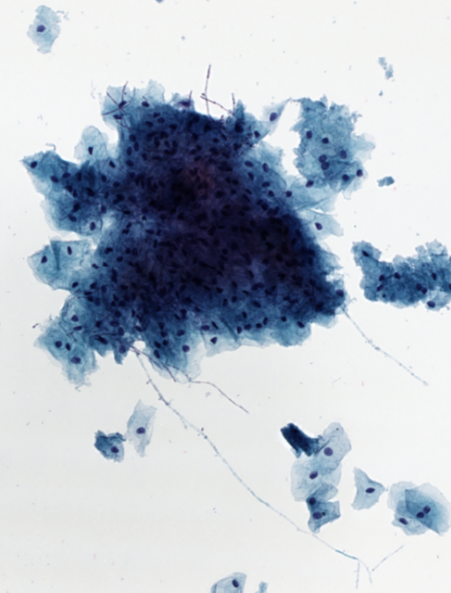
Cervical Pap test under the microscope.
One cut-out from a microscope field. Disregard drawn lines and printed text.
{"finding": "Candida spp.", "category": "organism"}